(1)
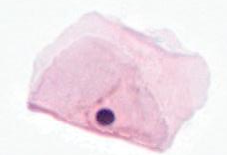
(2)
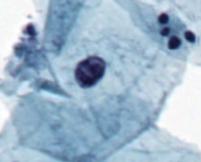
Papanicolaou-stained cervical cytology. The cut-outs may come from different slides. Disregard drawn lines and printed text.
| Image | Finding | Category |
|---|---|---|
| 1 | superficial squamous cell(s) | normal cellular component |
| 2 | intermediate squamous cell(s) | normal cellular component |